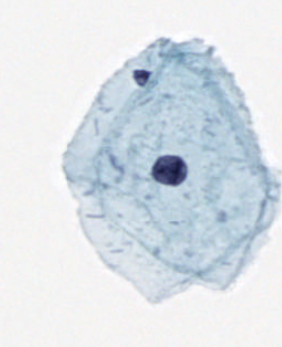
Pap test, light microscopy.
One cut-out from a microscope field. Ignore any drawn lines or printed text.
Finding: intermediate squamous cell(s)
Category: normal cellular component